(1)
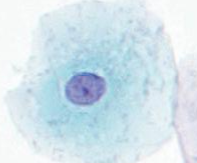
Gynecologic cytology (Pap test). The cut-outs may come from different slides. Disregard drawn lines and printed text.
This shows intermediate squamous cell(s).
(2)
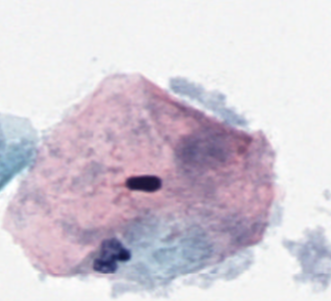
Superficial squamous cell(s).